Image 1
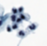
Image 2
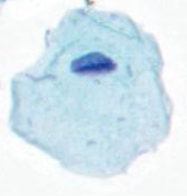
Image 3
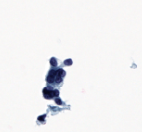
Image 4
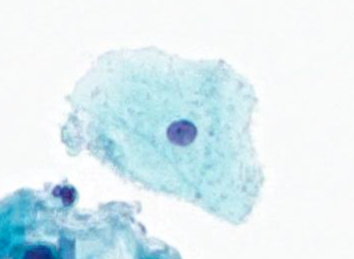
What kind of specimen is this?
Cervical Pap test under the microscope.
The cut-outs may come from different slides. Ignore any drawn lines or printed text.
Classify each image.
Image 1: neutrophil(s)
Image 2: intermediate squamous cell(s)
Image 3: high-grade squamous intraepithelial lesion (HSIL)
Image 4: intermediate squamous cell(s)